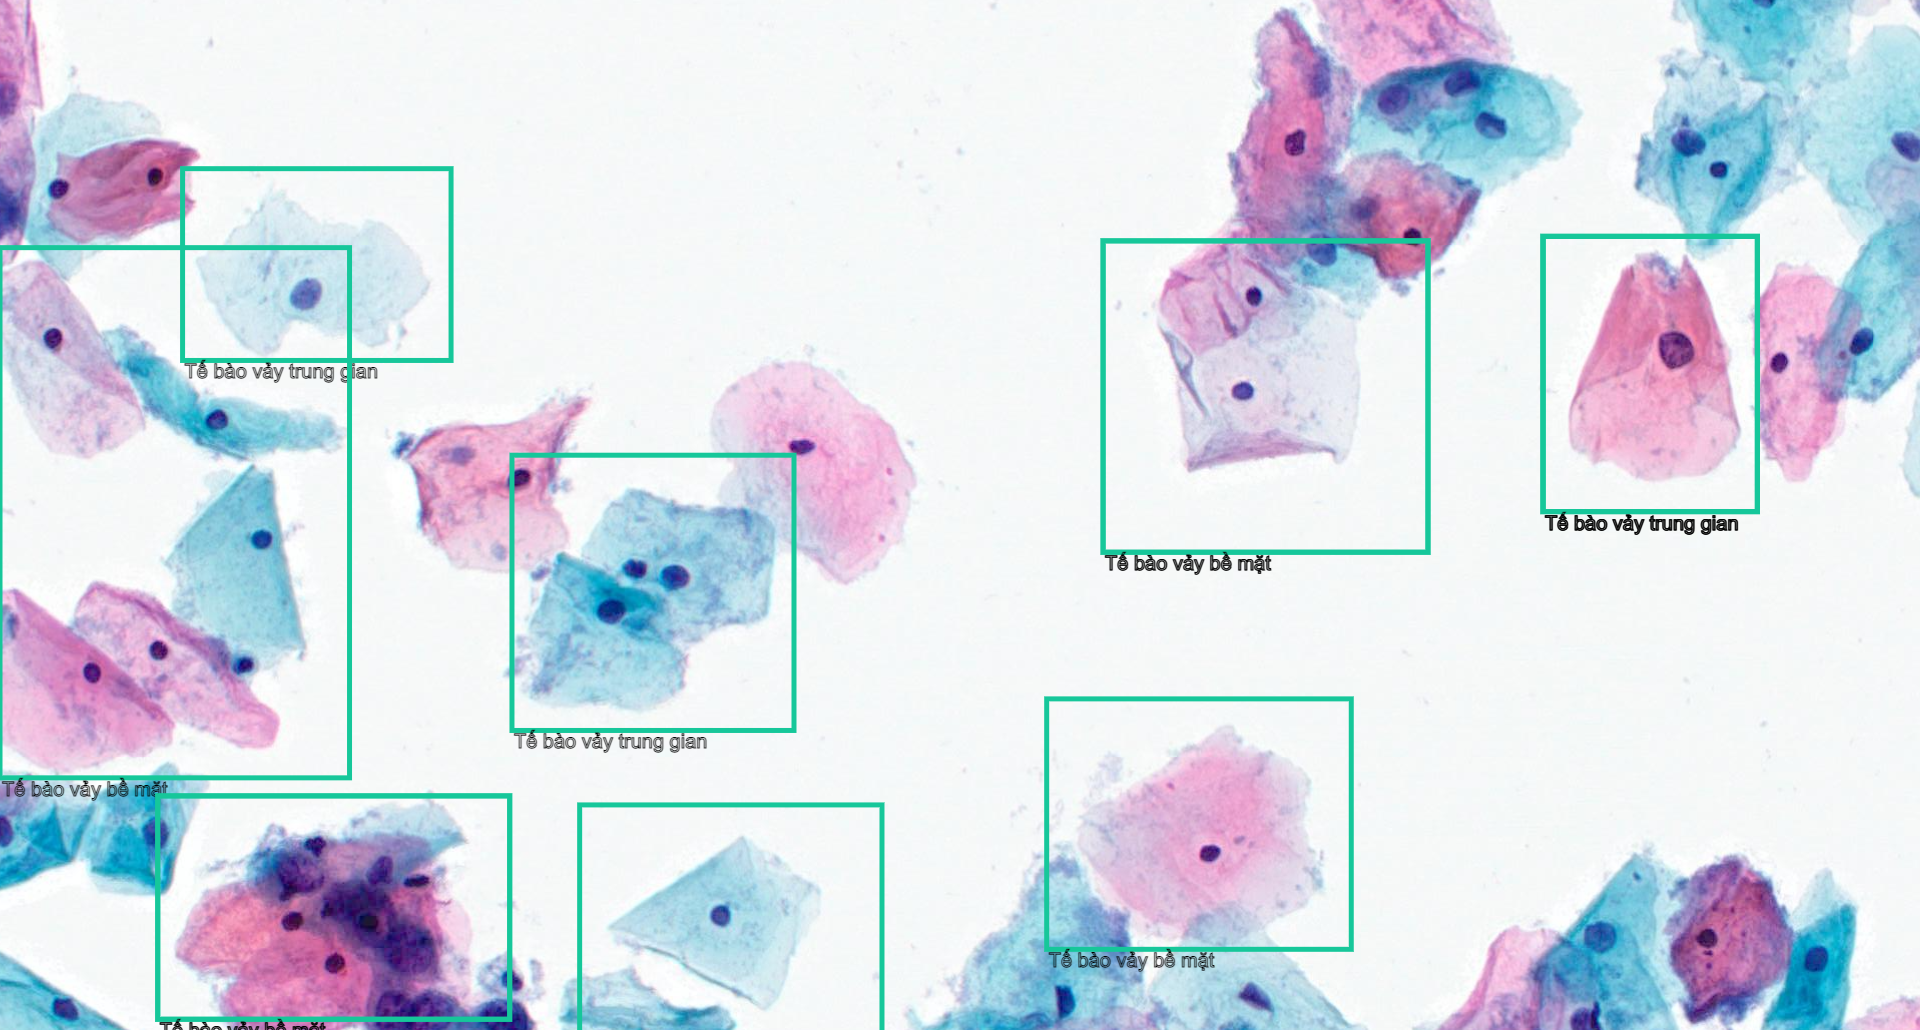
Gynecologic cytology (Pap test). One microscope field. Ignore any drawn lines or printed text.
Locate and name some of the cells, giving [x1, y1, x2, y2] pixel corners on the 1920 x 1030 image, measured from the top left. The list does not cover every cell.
Superficial squamous cell(s) at [0, 248, 350, 778]
Intermediate squamous cell(s) at [183, 169, 451, 360]
Intermediate squamous cell(s) at [512, 455, 794, 730]
Superficial squamous cell(s) at [580, 805, 882, 1030]
Superficial squamous cell(s) at [686, 329, 979, 597]
Superficial squamous cell(s) at [1047, 699, 1351, 949]
Superficial squamous cell(s) at [1103, 241, 1428, 552]
ASC-US at [1543, 236, 1757, 512]